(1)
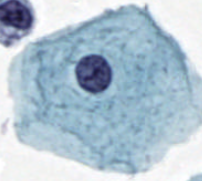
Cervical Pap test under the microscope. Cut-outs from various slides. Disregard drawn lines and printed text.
{"finding": "intermediate squamous cell(s)", "category": "normal cellular component"}
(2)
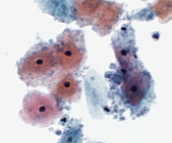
{"finding": "Gardnerella vaginalis", "category": "organism"}
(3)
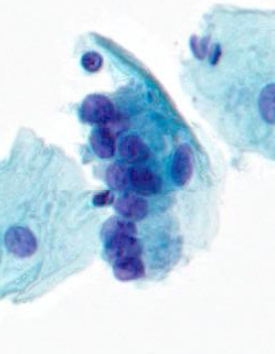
{"finding": "endocervical cell(s)", "category": "normal cellular component"}
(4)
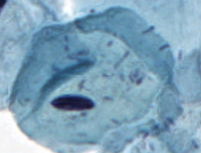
{"finding": "superficial squamous cell(s)", "category": "normal cellular component"}